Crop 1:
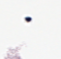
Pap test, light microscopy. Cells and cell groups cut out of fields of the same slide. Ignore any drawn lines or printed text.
Interpretation: lymphocyte(s).
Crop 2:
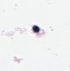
Interpretation: lymphocyte(s).
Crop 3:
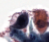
This shows HSIL.
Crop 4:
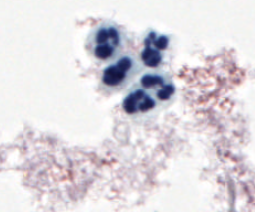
Read as neutrophil(s).
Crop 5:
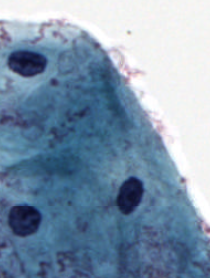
Read as intermediate squamous cell(s).
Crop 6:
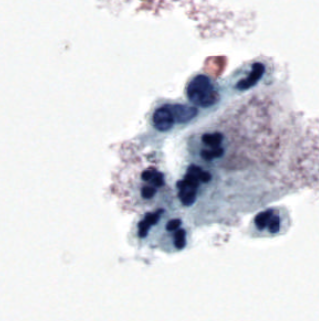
Atypical squamous cells, cannot exclude HSIL (ASC-H). Category: epithelial cell abnormality, squamous.